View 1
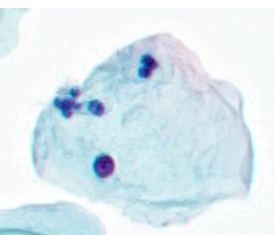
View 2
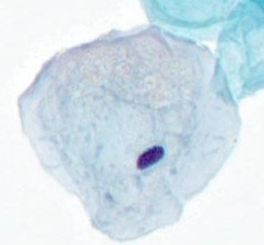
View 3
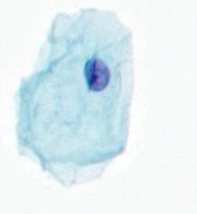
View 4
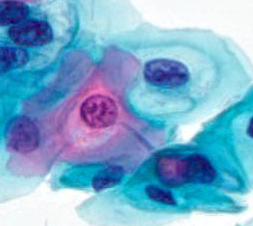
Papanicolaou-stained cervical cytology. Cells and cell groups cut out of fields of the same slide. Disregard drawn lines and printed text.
View 1: superficial squamous cell(s)
View 2: superficial squamous cell(s)
View 3: intermediate squamous cell(s)
View 4: low-grade squamous intraepithelial lesion (LSIL)